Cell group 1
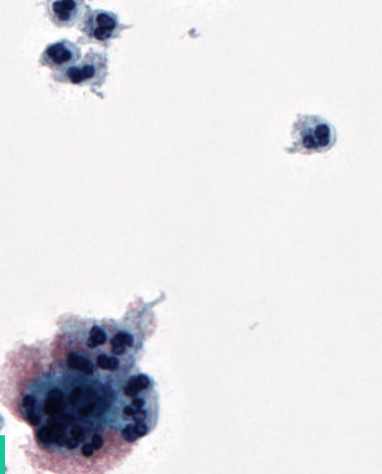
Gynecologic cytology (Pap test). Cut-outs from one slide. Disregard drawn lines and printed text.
{"finding": "neutrophil(s)"}
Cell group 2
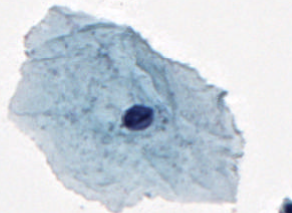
{"finding": "intermediate squamous cell(s)", "category": "normal cellular component"}